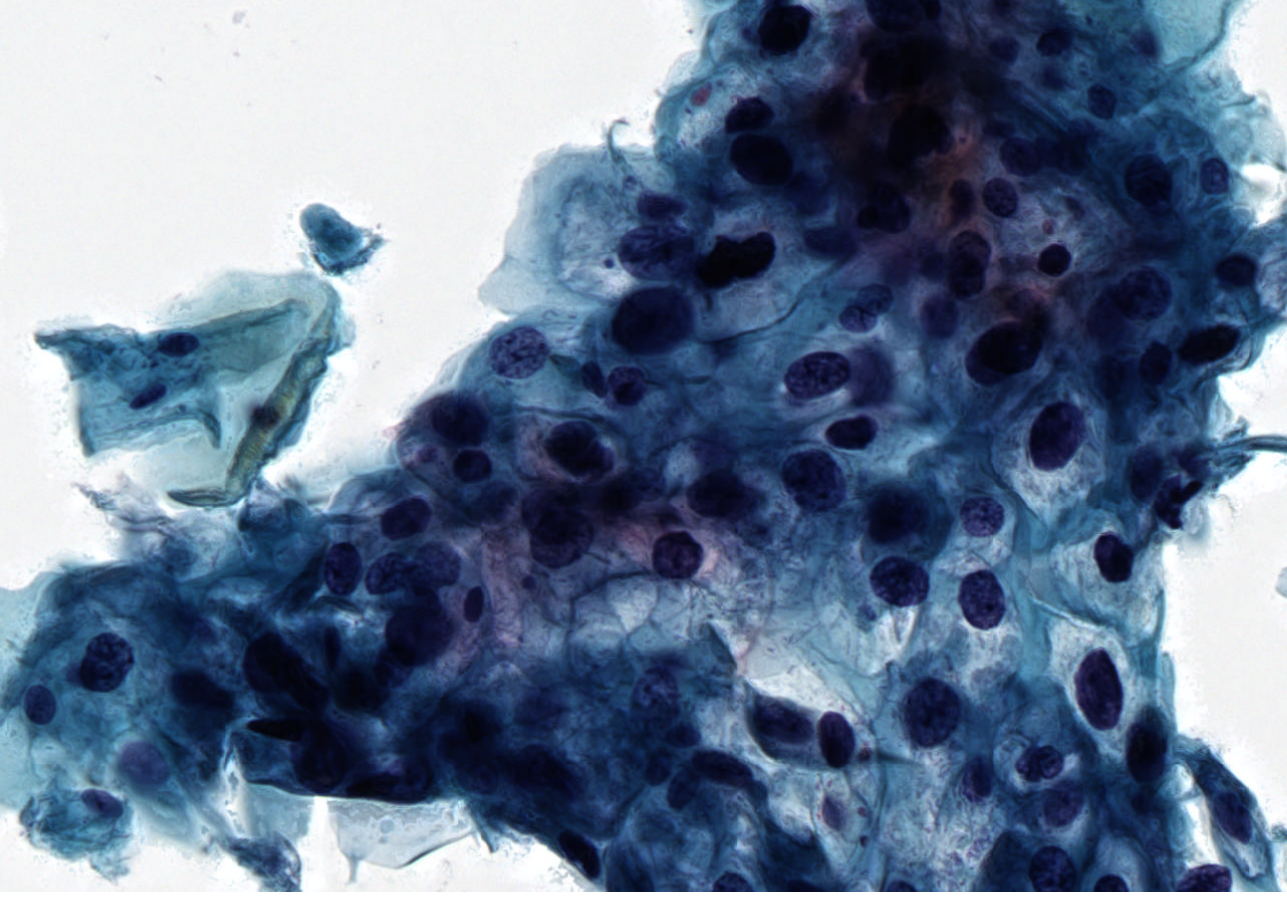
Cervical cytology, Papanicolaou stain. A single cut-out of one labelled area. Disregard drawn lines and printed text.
LSIL.